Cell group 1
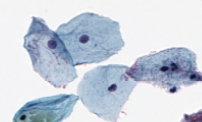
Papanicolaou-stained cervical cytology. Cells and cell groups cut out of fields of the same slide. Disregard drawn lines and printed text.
Intermediate squamous cell(s).
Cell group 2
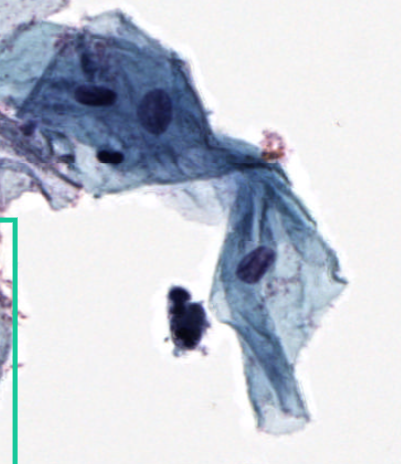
Interpretation: intermediate squamous cell(s).
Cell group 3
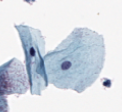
This shows intermediate squamous cell(s).
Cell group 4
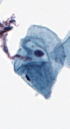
Intermediate squamous cell(s).
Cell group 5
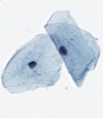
Seen here: intermediate squamous cell(s) (category: normal cellular component).